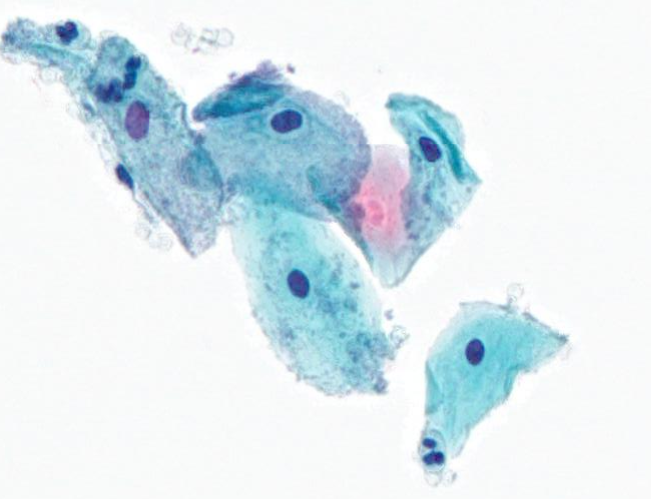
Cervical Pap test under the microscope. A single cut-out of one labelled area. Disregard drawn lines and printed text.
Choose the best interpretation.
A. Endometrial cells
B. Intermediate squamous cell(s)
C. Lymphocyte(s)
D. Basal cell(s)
B. Intermediate squamous cell(s)